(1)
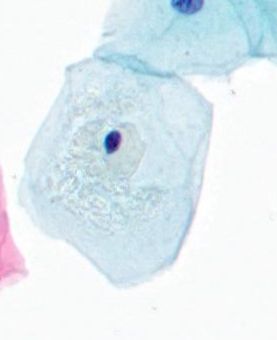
Gynecologic cytology (Pap test).
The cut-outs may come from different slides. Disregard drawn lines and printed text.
Interpretation: superficial squamous cell(s).
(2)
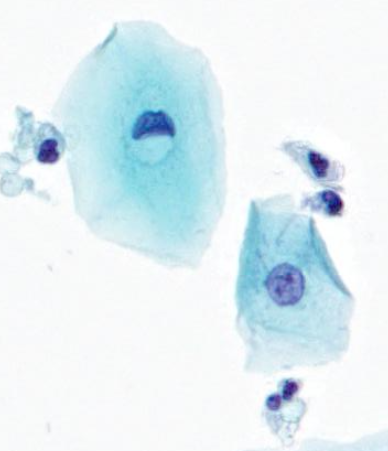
Seen here: intermediate squamous cell(s) (category: normal cellular component).
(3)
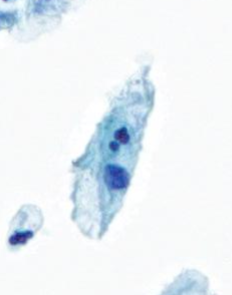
Seen here: intermediate squamous cell(s) (category: normal cellular component).
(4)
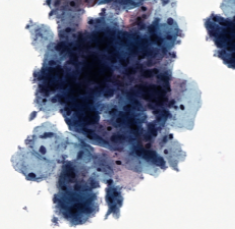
Seen here: Gardnerella vaginalis (shift in flora suggestive of bacterial vaginosis) (category: organism).
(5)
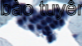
The finding here is endocervical cell(s).
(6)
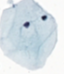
Superficial squamous cell(s). Category: normal cellular component.